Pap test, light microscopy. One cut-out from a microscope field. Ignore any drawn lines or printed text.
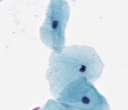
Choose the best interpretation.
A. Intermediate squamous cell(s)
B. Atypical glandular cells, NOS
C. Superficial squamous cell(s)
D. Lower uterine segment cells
A. Intermediate squamous cell(s)